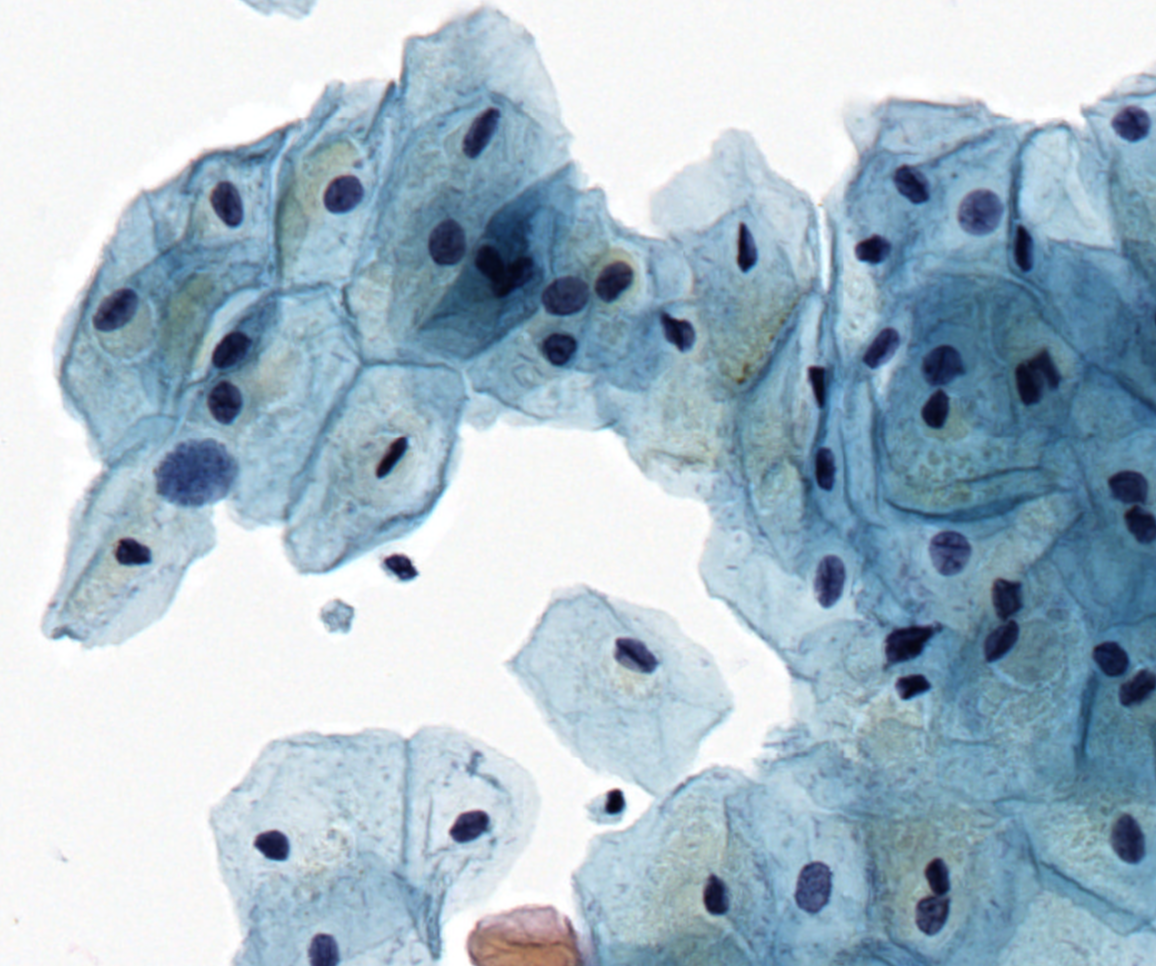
Papanicolaou-stained cervical cytology.
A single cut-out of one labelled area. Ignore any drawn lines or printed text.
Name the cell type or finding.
The finding here is intermediate squamous cell(s).